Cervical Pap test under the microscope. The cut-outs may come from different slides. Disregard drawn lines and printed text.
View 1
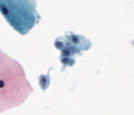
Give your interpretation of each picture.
Trichomonas vaginalis. Category: organism.
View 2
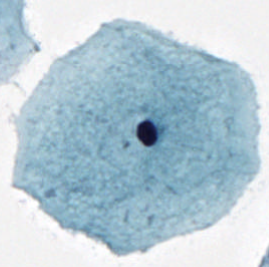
Seen here: superficial squamous cell(s) (category: normal cellular component).
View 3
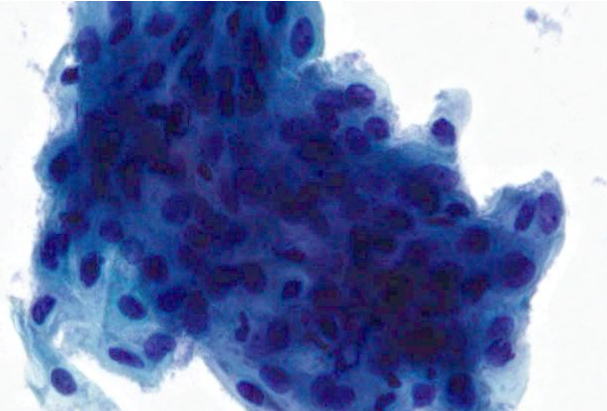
Squamous metaplasia.
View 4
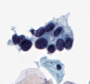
Seen here: HSIL (category: epithelial cell abnormality, squamous).
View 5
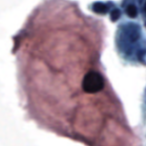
Superficial squamous cell(s). Category: normal cellular component.